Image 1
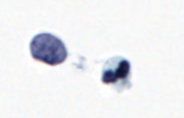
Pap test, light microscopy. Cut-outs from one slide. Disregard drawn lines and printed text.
Polymorphonuclear neutrophil(s).
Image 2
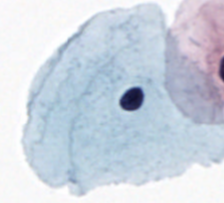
Read as intermediate squamous cell(s).
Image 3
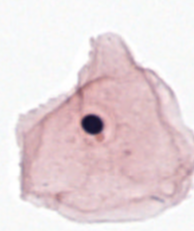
Superficial squamous cell(s). Category: normal cellular component.
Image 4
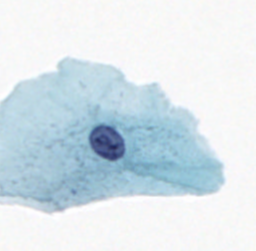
Seen here: intermediate squamous cell(s) (category: normal cellular component).
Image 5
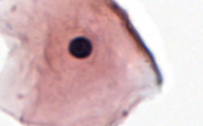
Read as superficial squamous cell(s).